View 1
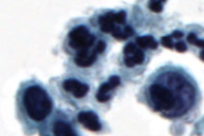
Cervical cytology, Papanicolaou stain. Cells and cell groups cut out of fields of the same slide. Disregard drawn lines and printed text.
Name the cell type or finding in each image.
Seen here: HSIL (category: epithelial cell abnormality, squamous).
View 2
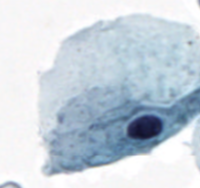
The finding here is superficial squamous cell(s).
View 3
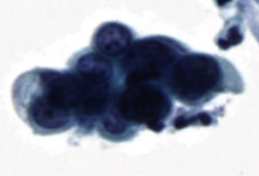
HSIL.
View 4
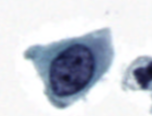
The finding here is ASC-H.
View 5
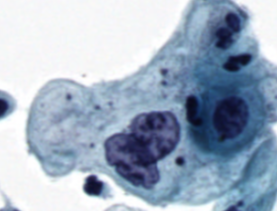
The finding here is low-grade squamous intraepithelial lesion (LSIL).
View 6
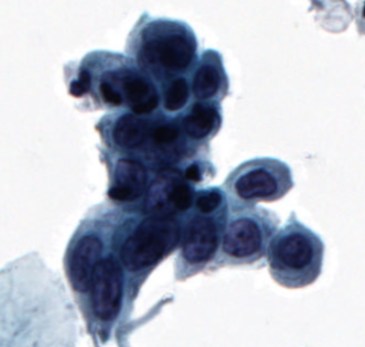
This shows HSIL.